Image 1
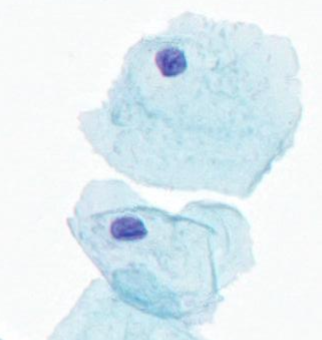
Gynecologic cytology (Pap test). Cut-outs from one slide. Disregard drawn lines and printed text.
The finding here is intermediate squamous cell(s).
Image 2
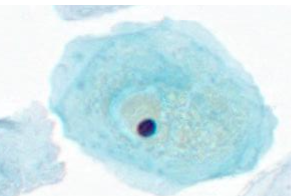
Superficial squamous cell(s). Category: normal cellular component.
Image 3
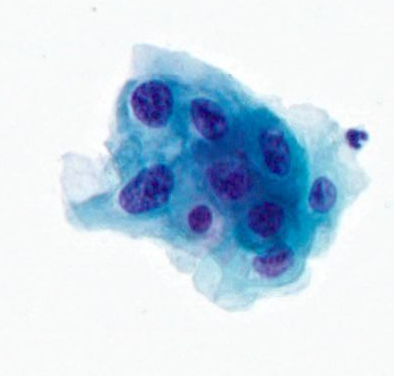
Read as atypical squamous cells of undetermined significance (ASC-US).
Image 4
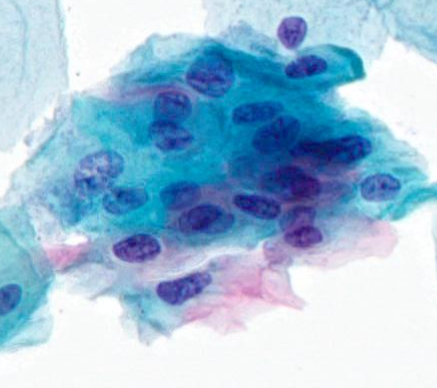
Seen here: atypical squamous cells of undetermined significance (ASC-US) (category: epithelial cell abnormality, squamous).
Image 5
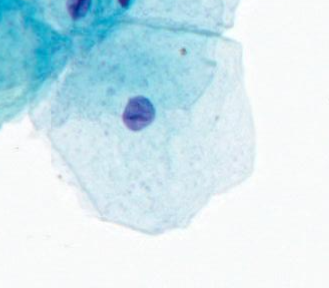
Interpretation: intermediate squamous cell(s).
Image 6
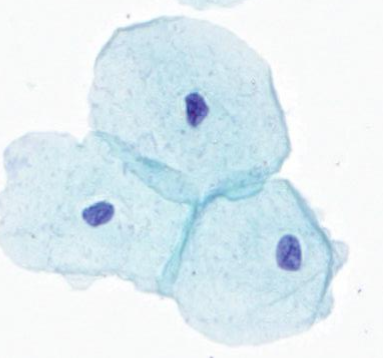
This shows intermediate squamous cell(s).
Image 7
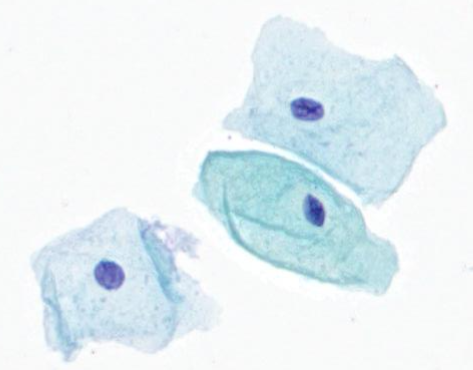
Seen here: intermediate squamous cell(s) (category: normal cellular component).
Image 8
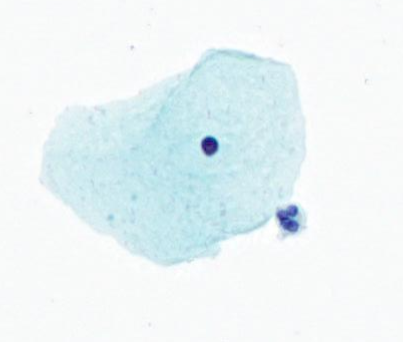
Seen here: superficial squamous cell(s) (category: normal cellular component).